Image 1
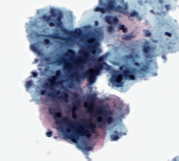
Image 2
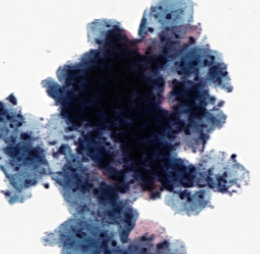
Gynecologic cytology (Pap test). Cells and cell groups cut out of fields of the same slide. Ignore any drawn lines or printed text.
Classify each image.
Image 1: Gardnerella vaginalis
Image 2: Gardnerella vaginalis